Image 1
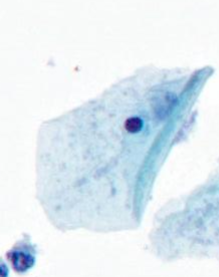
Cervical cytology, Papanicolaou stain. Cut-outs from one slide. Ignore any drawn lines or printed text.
{"finding": "intermediate squamous cell(s)", "category": "normal cellular component"}
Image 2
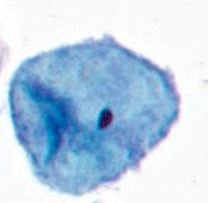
{"finding": "Gardnerella vaginalis", "category": "organism"}
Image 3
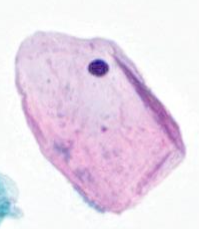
{"finding": "superficial squamous cell(s)", "category": "normal cellular component"}